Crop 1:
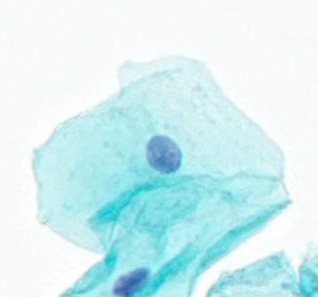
Cervical Pap test under the microscope.
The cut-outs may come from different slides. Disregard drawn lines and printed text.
This shows intermediate squamous cell(s).
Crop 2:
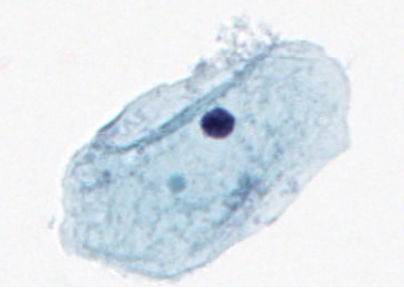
Intermediate squamous cell(s). Category: normal cellular component.
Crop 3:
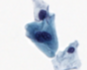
ASC-US.
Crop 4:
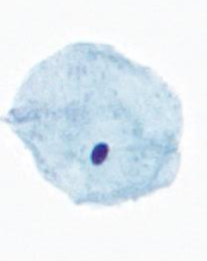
This shows superficial squamous cell(s).
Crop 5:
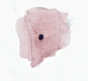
Seen here: superficial squamous cell(s) (category: normal cellular component).
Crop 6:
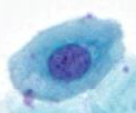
Squamous metaplasia. Category: non-neoplastic finding.
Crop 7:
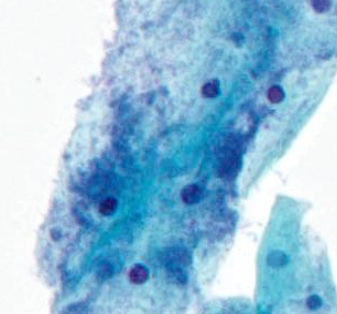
Seen here: Gardnerella vaginalis (category: organism).
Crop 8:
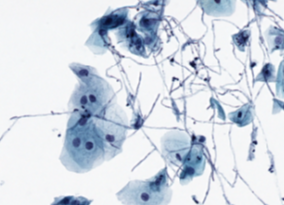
Candida spp. Category: organism.